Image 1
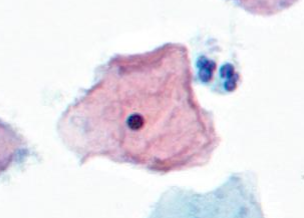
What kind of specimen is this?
Gynecologic cytology (Pap test).
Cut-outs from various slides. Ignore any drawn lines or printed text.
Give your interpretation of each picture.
Read as superficial squamous cell(s).
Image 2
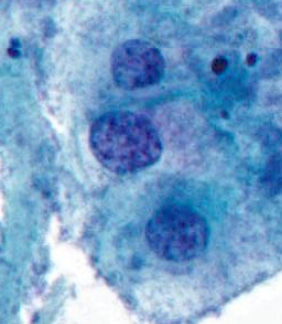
This shows low-grade squamous intraepithelial lesion (LSIL).
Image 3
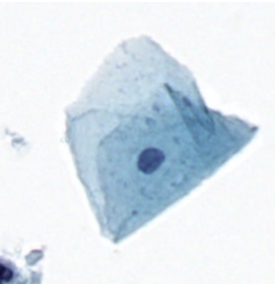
The finding here is intermediate squamous cell(s).
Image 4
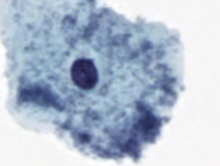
The finding here is intermediate squamous cell(s).
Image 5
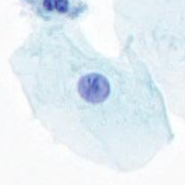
Intermediate squamous cell(s).